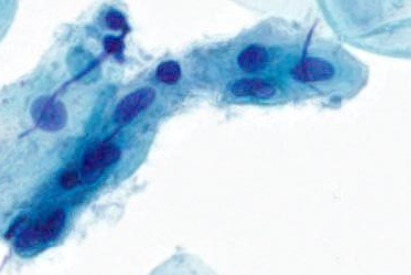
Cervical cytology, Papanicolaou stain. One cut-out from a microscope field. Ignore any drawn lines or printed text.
This shows squamous metaplasia.